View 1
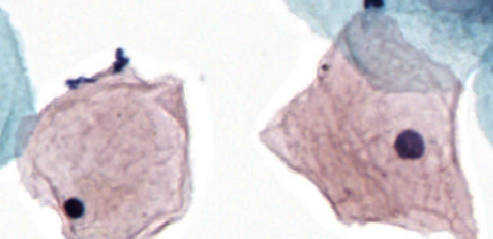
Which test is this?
Papanicolaou-stained cervical cytology.
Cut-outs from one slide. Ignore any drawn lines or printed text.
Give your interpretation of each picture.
Interpretation: superficial squamous cell(s).
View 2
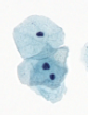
The finding here is intermediate squamous cell(s).